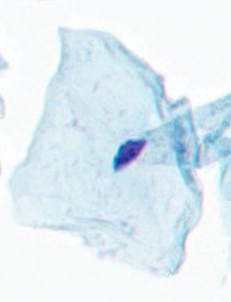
Papanicolaou-stained cervical cytology.
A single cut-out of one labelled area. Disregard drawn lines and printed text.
Finding: atypical squamous cells of undetermined significance (ASC-US)
Category: epithelial cell abnormality, squamous